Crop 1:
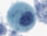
Papanicolaou-stained cervical cytology.
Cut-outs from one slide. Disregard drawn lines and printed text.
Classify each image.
Read as squamous cell(s) with repair.
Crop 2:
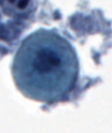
This shows parabasal cell(s).
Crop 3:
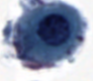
Seen here: parabasal cell(s) (category: normal cellular component).
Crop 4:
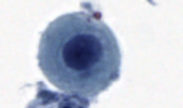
The finding here is parabasal cell(s).